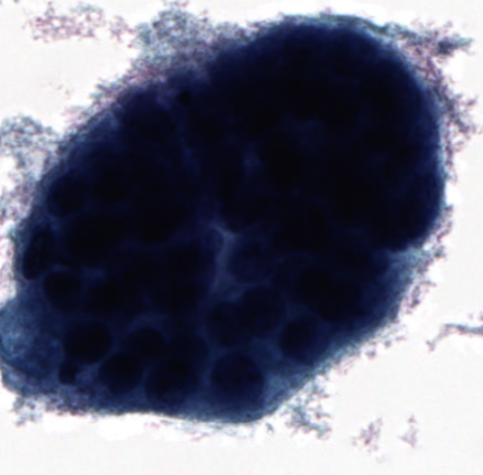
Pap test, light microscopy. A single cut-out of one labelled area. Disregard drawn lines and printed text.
Atypical glandular cells, favor neoplastic. Category: epithelial cell abnormality, glandular.